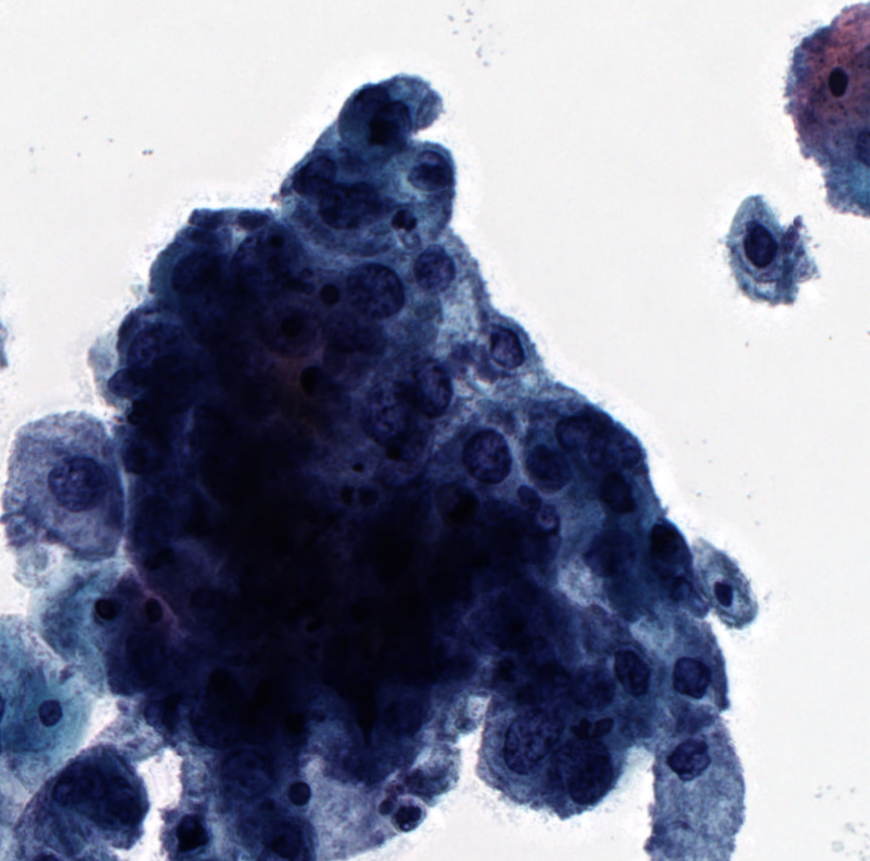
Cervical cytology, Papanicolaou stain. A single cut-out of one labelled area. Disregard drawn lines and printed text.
This shows high-grade squamous intraepithelial lesion (HSIL).